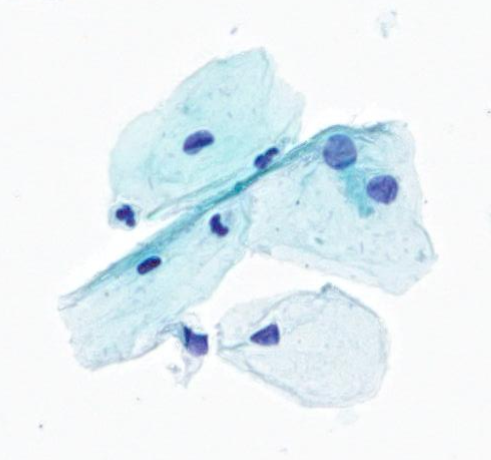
Cervical Pap test under the microscope.
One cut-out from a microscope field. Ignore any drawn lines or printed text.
Superficial squamous cell(s). Category: normal cellular component.